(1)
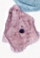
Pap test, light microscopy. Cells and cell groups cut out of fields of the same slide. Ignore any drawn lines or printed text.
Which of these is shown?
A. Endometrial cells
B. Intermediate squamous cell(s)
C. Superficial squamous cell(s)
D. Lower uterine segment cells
C. Superficial squamous cell(s)
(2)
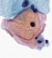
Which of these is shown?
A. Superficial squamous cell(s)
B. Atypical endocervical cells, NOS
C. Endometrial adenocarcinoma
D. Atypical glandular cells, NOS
A. Superficial squamous cell(s)